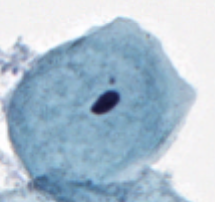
Pap test, light microscopy.
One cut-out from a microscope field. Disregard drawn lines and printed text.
Finding: superficial squamous cell(s)
Category: normal cellular component